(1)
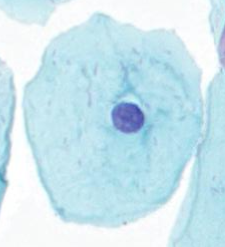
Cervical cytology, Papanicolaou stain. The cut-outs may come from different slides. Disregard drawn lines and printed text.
Finding: intermediate squamous cell(s)
Category: normal cellular component
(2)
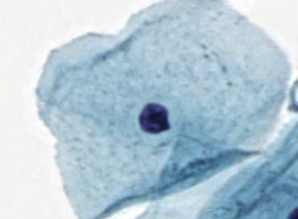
Finding: intermediate squamous cell(s)
Category: normal cellular component